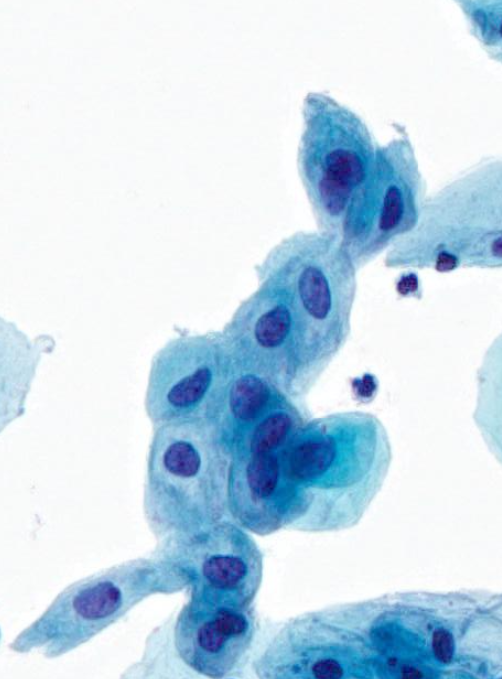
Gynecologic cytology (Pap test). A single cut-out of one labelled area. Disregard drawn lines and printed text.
Finding: squamous metaplasia
Category: non-neoplastic finding